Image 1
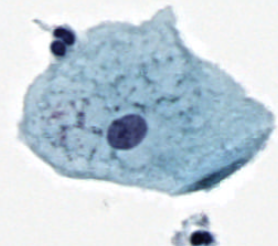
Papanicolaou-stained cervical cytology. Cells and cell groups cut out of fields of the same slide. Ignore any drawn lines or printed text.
Finding: intermediate squamous cell(s)
Category: normal cellular component
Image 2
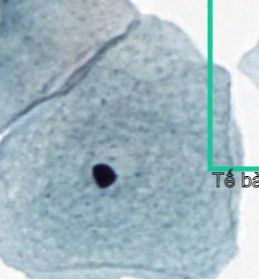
Finding: intermediate squamous cell(s)
Category: normal cellular component
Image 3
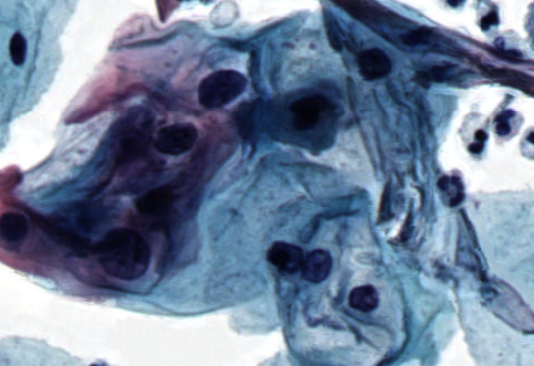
Finding: low-grade squamous intraepithelial lesion (LSIL)
Category: epithelial cell abnormality, squamous
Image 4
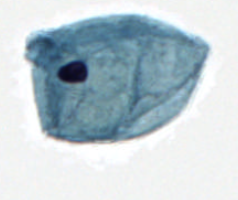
Finding: intermediate squamous cell(s)
Category: normal cellular component